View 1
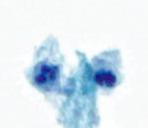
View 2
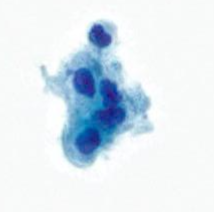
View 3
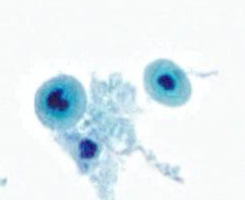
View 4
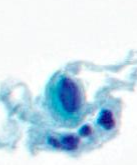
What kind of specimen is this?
Pap test, light microscopy.
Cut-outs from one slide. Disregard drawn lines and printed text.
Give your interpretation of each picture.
View 1: neutrophil(s)
View 2: squamous metaplasia
View 3: squamous metaplasia
View 4: squamous metaplasia